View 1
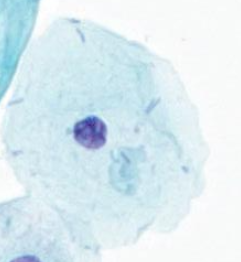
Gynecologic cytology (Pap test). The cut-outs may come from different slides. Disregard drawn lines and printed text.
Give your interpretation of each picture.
The finding here is superficial squamous cell(s).
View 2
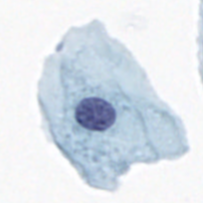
Read as intermediate squamous cell(s).
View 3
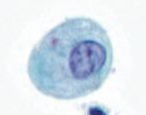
Interpretation: parabasal cell(s).
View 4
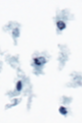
Interpretation: polymorphonuclear neutrophil(s).
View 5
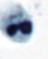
Interpretation: polymorphonuclear neutrophil(s).
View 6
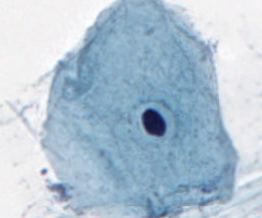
Interpretation: superficial squamous cell(s).